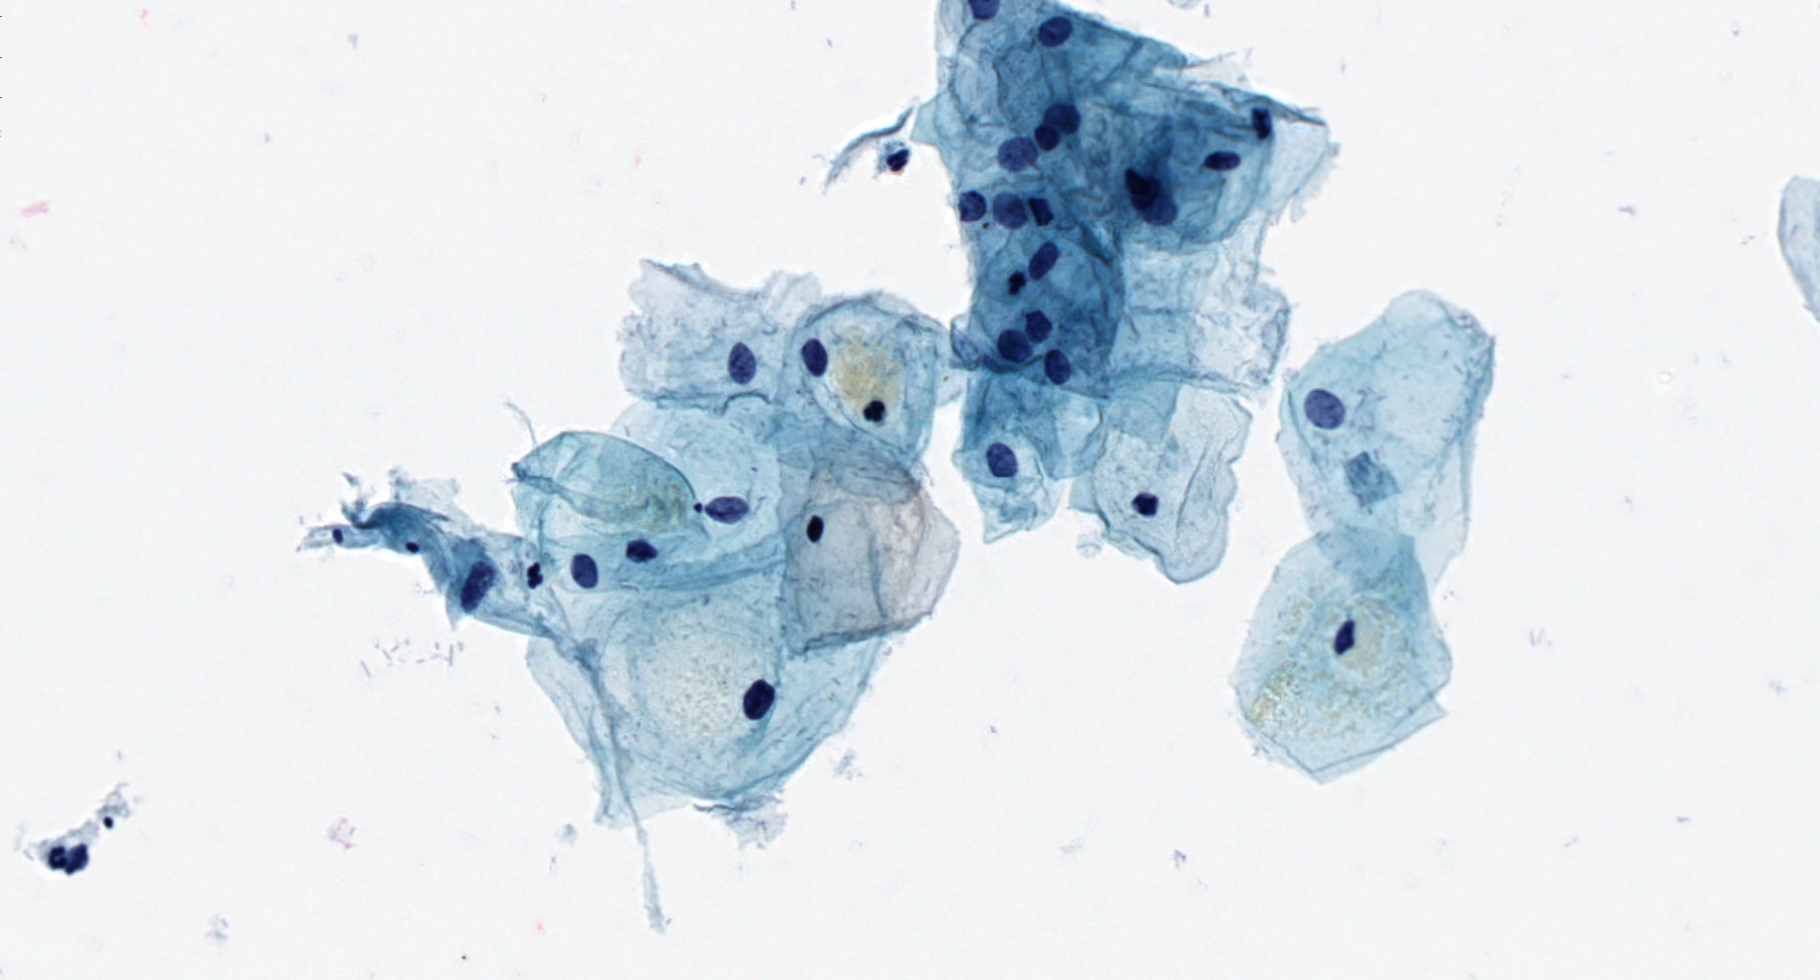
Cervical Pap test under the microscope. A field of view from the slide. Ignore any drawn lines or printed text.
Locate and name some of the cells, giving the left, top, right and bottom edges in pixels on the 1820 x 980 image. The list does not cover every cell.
- left=766, top=375, right=972, bottom=652: superficial squamous cell(s)
- left=1065, top=350, right=1264, bottom=602: superficial squamous cell(s)
- left=1212, top=513, right=1465, bottom=796: superficial squamous cell(s)
- left=1269, top=276, right=1544, bottom=621: intermediate squamous cell(s)